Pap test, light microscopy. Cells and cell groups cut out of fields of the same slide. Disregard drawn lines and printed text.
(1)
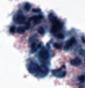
{"finding": "HSV-infected cell(s)", "category": "organism"}
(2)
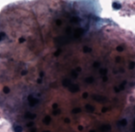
{"finding": "Gardnerella vaginalis", "category": "organism"}
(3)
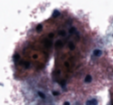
{"finding": "Gardnerella vaginalis", "category": "organism"}
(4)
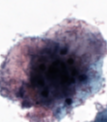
{"finding": "Gardnerella vaginalis", "category": "organism"}